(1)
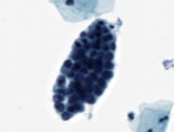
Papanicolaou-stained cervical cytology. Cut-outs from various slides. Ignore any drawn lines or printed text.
Interpretation: endocervical cell(s).
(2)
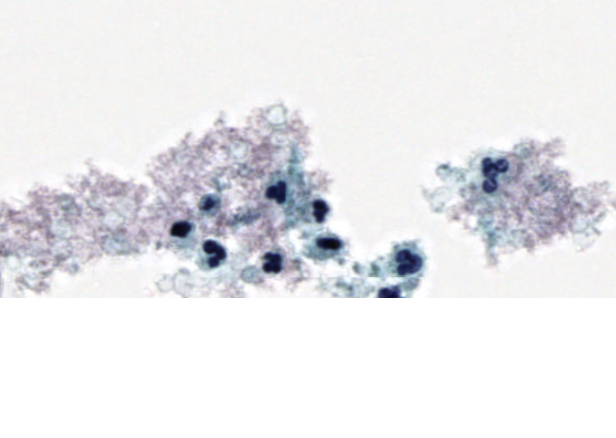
The finding here is polymorphonuclear neutrophil(s).